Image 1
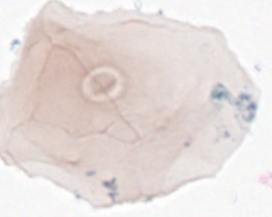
Papanicolaou-stained cervical cytology.
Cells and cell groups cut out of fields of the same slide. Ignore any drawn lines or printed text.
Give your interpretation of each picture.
Superficial squamous cell(s). Category: normal cellular component.
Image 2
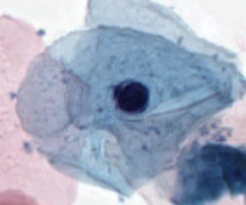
The finding here is intermediate squamous cell(s).
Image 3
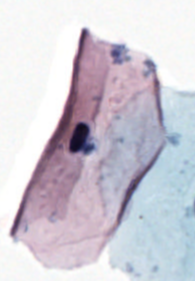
This shows superficial squamous cell(s).